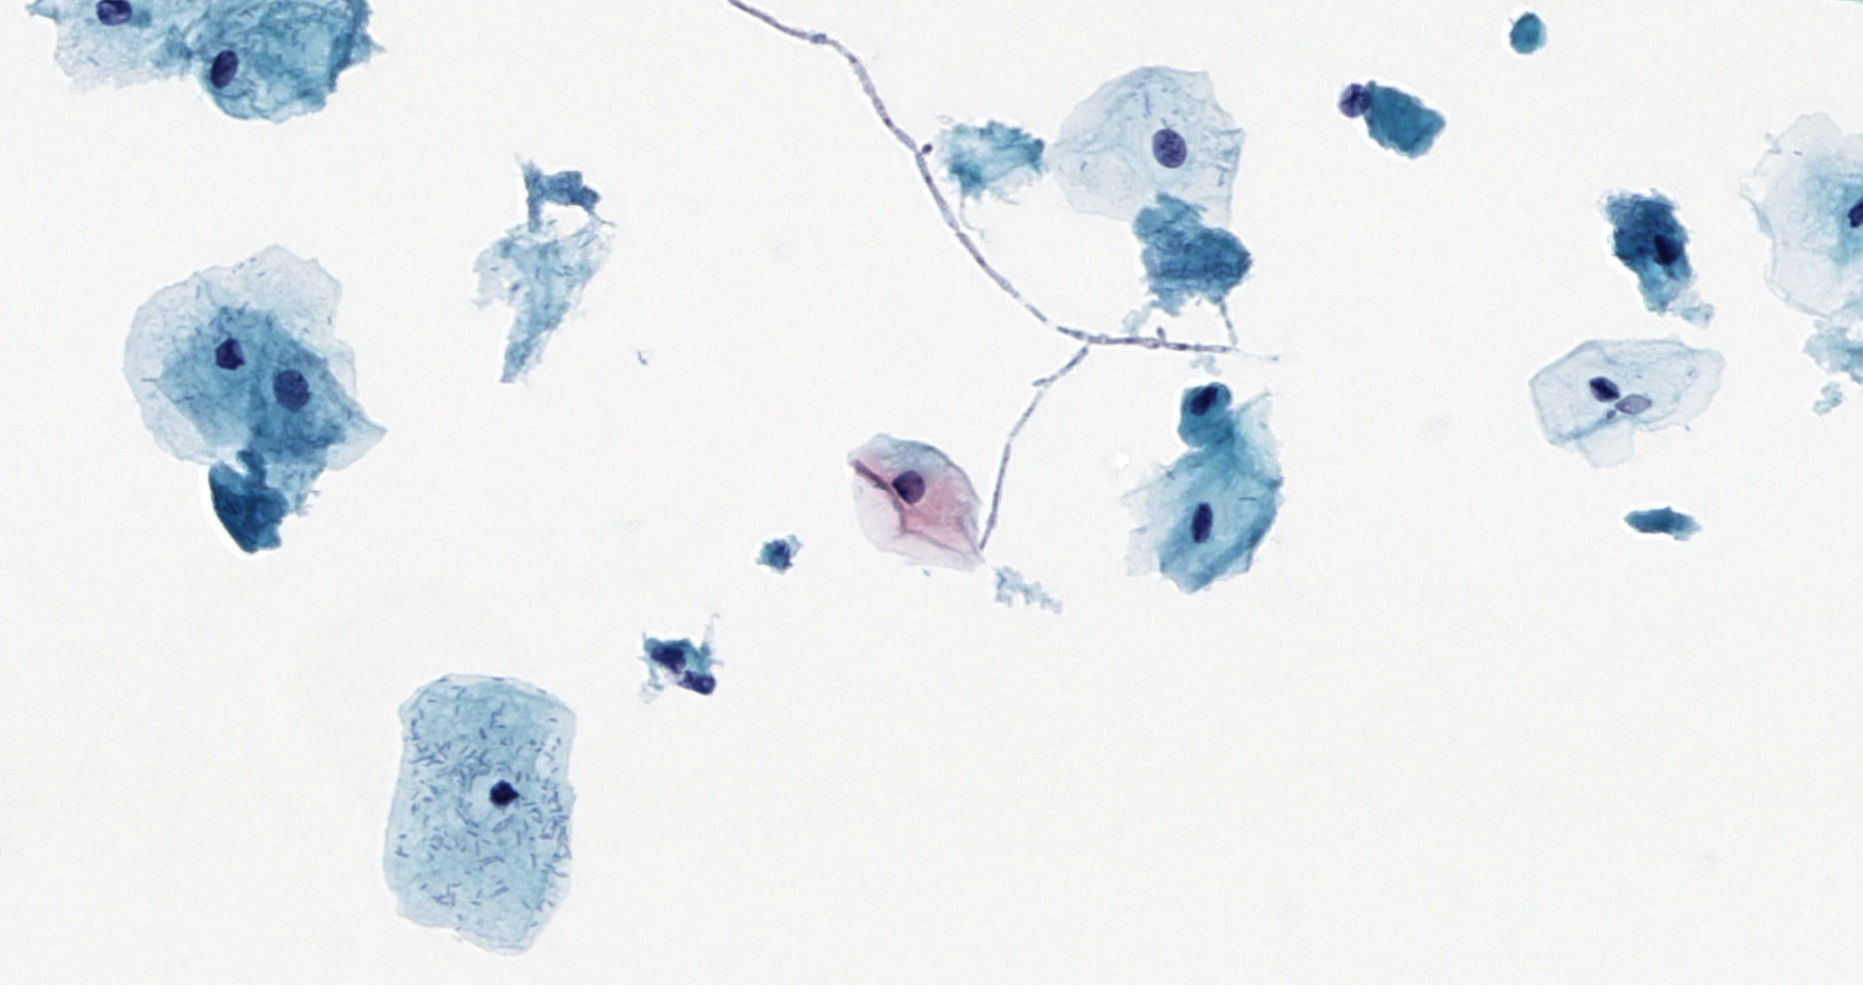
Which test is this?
Cervical Pap test under the microscope.
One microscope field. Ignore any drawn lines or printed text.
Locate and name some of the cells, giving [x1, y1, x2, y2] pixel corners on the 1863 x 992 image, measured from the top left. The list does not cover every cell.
- [326, 641, 648, 953]: intermediate squamous cell(s)
- [719, 0, 1286, 552]: fungal organisms morphologically consistent with Candida spp.